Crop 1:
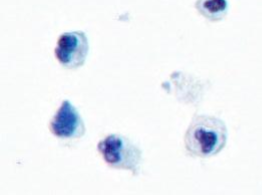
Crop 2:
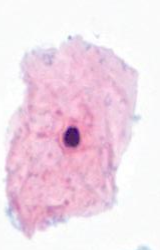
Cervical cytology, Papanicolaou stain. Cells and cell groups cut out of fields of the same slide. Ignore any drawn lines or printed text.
Crop 1: polymorphonuclear neutrophil(s)
Crop 2: superficial squamous cell(s)